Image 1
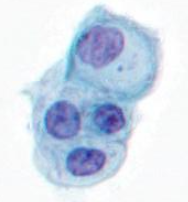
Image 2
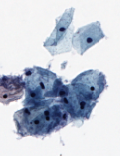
Papanicolaou-stained cervical cytology.
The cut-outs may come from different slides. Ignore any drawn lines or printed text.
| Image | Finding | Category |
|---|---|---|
| 1 | atypical squamous cells, cannot exclude HSIL (ASC-H) | epithelial cell abnormality, squamous |
| 2 | Gardnerella vaginalis | organism |